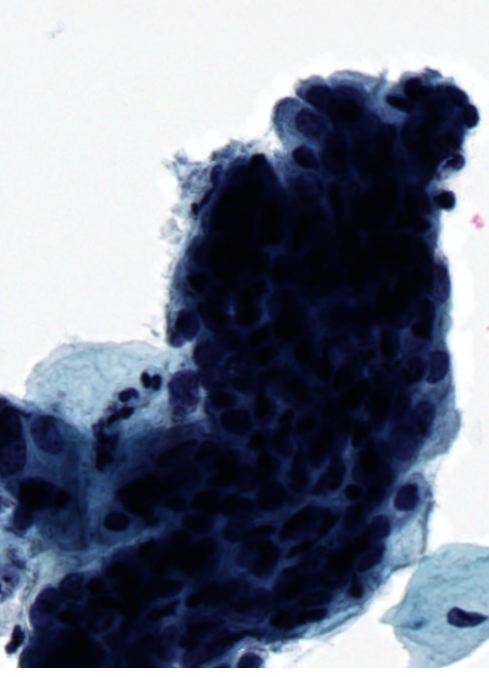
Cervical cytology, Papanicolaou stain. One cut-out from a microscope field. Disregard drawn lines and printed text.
Finding: endocervical cell(s)
Category: normal cellular component